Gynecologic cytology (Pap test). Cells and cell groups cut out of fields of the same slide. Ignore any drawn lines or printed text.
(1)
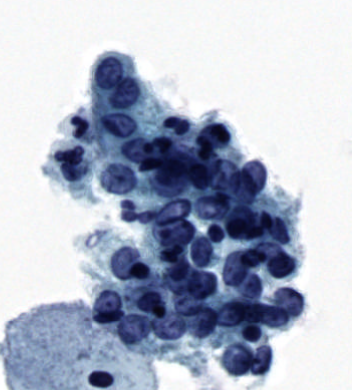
Seen here: HSIL (category: epithelial cell abnormality, squamous).
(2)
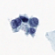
Read as HSIL.